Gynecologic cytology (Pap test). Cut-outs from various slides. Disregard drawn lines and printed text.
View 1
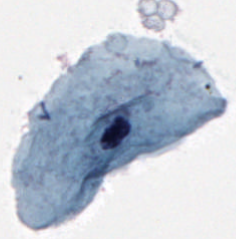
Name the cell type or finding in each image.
Intermediate squamous cell(s). Category: normal cellular component.
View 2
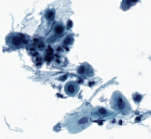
Seen here: parabasal cell(s) (category: normal cellular component).
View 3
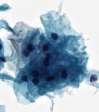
Read as ASC-US.
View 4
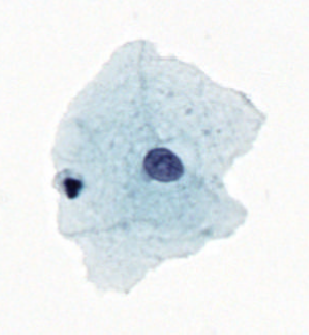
This shows intermediate squamous cell(s).
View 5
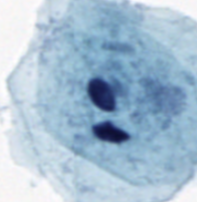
Read as superficial squamous cell(s).
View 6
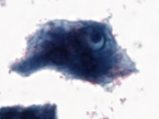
Seen here: cell(s) infected with herpes simplex virus (HSV) (category: organism).
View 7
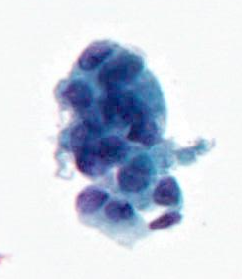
Endocervical glandular cell(s). Category: normal cellular component.
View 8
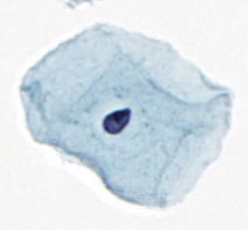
Read as superficial squamous cell(s).